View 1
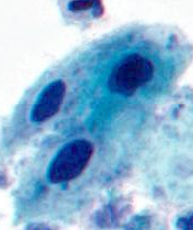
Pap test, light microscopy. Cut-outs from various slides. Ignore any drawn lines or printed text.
LSIL.
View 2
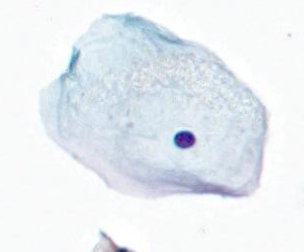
Seen here: superficial squamous cell(s) (category: normal cellular component).
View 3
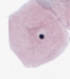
Superficial squamous cell(s). Category: normal cellular component.